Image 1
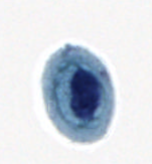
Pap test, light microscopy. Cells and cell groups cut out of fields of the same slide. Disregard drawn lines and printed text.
Interpretation: parabasal cell(s).
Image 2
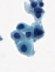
Interpretation: parabasal cell(s).
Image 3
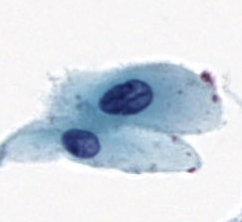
This shows parabasal cell(s).
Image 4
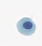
Seen here: parabasal cell(s) (category: normal cellular component).